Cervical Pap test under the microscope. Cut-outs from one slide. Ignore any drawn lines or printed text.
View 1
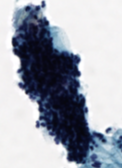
Endocervical cell(s).
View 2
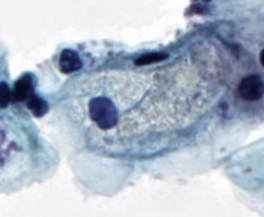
Seen here: intermediate squamous cell(s) (category: normal cellular component).
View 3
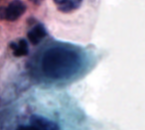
This shows basal cell(s).
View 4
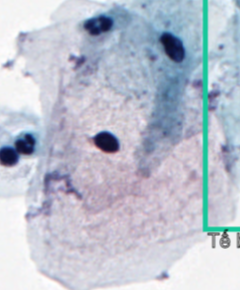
Interpretation: superficial squamous cell(s).
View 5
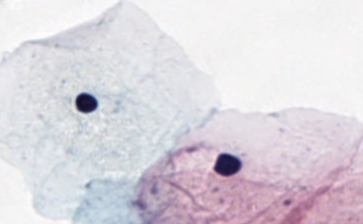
Superficial squamous cell(s).
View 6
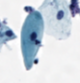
The finding here is squamous metaplasia.